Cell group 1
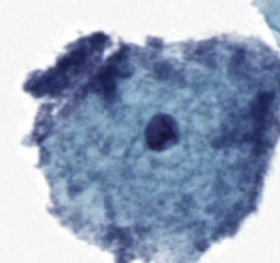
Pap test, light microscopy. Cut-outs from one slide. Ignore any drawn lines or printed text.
Interpretation: Gardnerella vaginalis (shift in flora suggestive of bacterial vaginosis).
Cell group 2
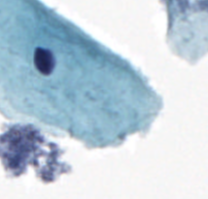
The finding here is superficial squamous cell(s).
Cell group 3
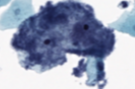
Gardnerella vaginalis (shift in flora suggestive of bacterial vaginosis). Category: organism.
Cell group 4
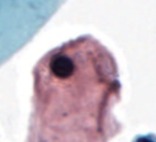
Seen here: superficial squamous cell(s) (category: normal cellular component).
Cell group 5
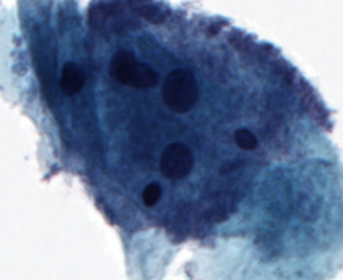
Read as Gardnerella vaginalis (shift in flora suggestive of bacterial vaginosis).
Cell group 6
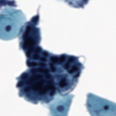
The finding here is endocervical cell(s).